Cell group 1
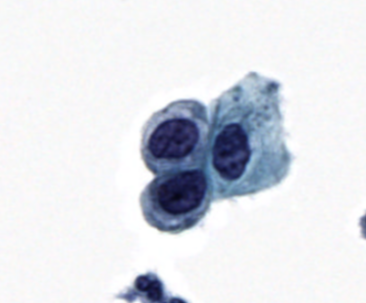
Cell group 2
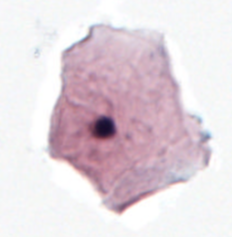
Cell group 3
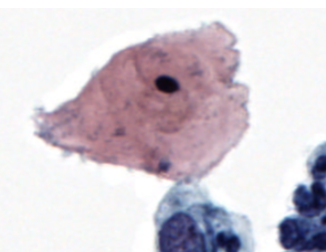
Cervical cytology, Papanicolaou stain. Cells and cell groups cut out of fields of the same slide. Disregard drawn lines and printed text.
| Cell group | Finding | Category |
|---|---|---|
| 1 | HSIL | epithelial cell abnormality, squamous |
| 2 | superficial squamous cell(s) | normal cellular component |
| 3 | superficial squamous cell(s) | normal cellular component |